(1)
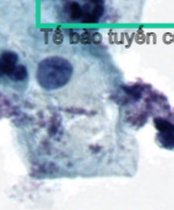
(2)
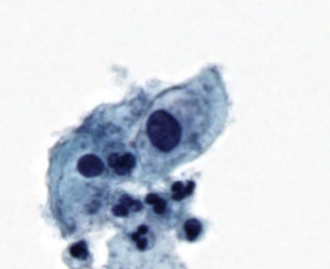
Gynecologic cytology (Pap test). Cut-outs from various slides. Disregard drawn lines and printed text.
Image 1: intermediate squamous cell(s)
Image 2: LSIL